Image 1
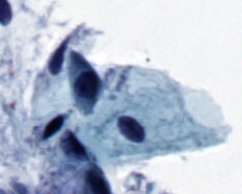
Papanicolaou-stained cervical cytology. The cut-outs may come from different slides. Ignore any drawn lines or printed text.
Intermediate squamous cell(s). Category: normal cellular component.
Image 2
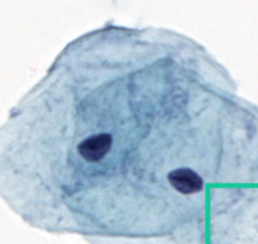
Seen here: intermediate squamous cell(s) (category: normal cellular component).
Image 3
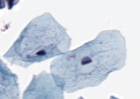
The finding here is intermediate squamous cell(s).
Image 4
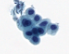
Basal cell(s).
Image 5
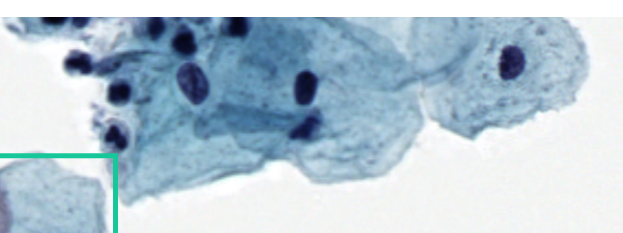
Read as intermediate squamous cell(s).
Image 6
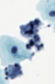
The finding here is polymorphonuclear neutrophil(s).